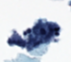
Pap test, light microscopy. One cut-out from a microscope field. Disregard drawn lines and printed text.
Read as shift in flora suggestive of bacterial vaginosis.